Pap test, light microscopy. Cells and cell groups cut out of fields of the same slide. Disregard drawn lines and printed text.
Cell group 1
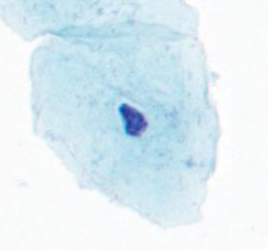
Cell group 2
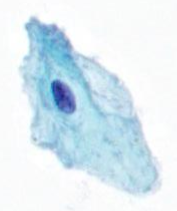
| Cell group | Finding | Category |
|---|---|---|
| 1 | intermediate squamous cell(s) | normal cellular component |
| 2 | intermediate squamous cell(s) | normal cellular component |